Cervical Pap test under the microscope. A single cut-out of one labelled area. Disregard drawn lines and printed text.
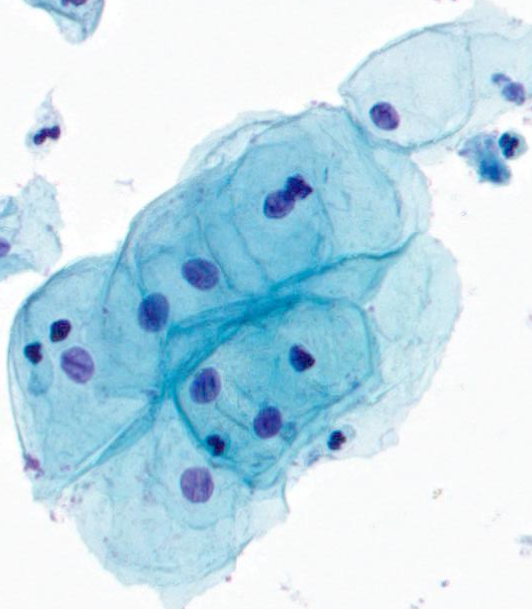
Read as intermediate squamous cell(s).